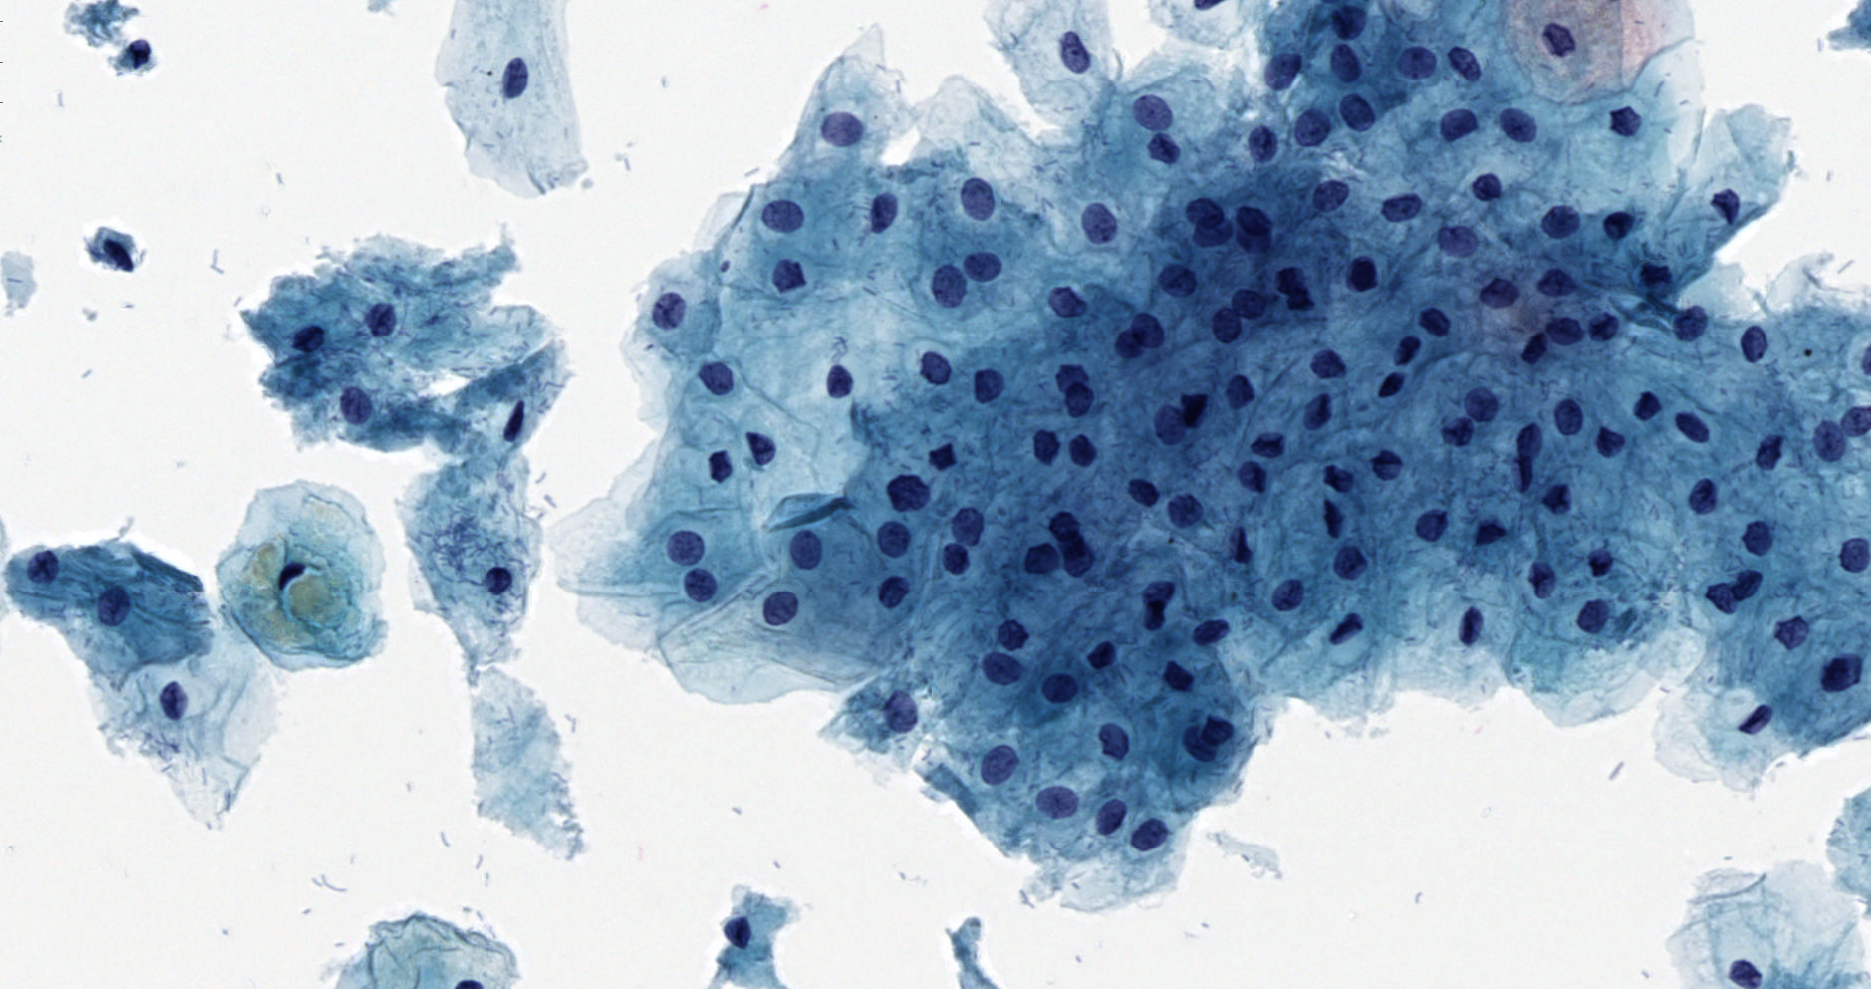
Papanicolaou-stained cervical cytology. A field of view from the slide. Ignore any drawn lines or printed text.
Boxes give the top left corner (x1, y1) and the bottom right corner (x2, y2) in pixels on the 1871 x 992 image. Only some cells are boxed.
1. Intermediate squamous cell(s): x1=544, y1=401, x2=919, y2=728